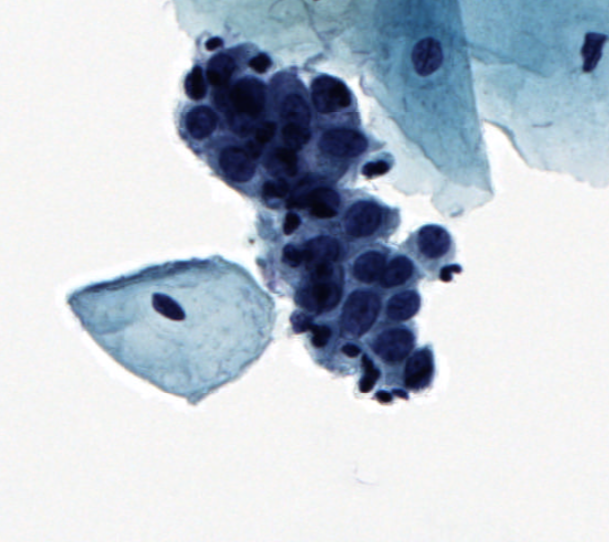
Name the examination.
Pap test, light microscopy.
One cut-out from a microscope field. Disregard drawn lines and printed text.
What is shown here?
Squamous metaplasia. Category: non-neoplastic finding.